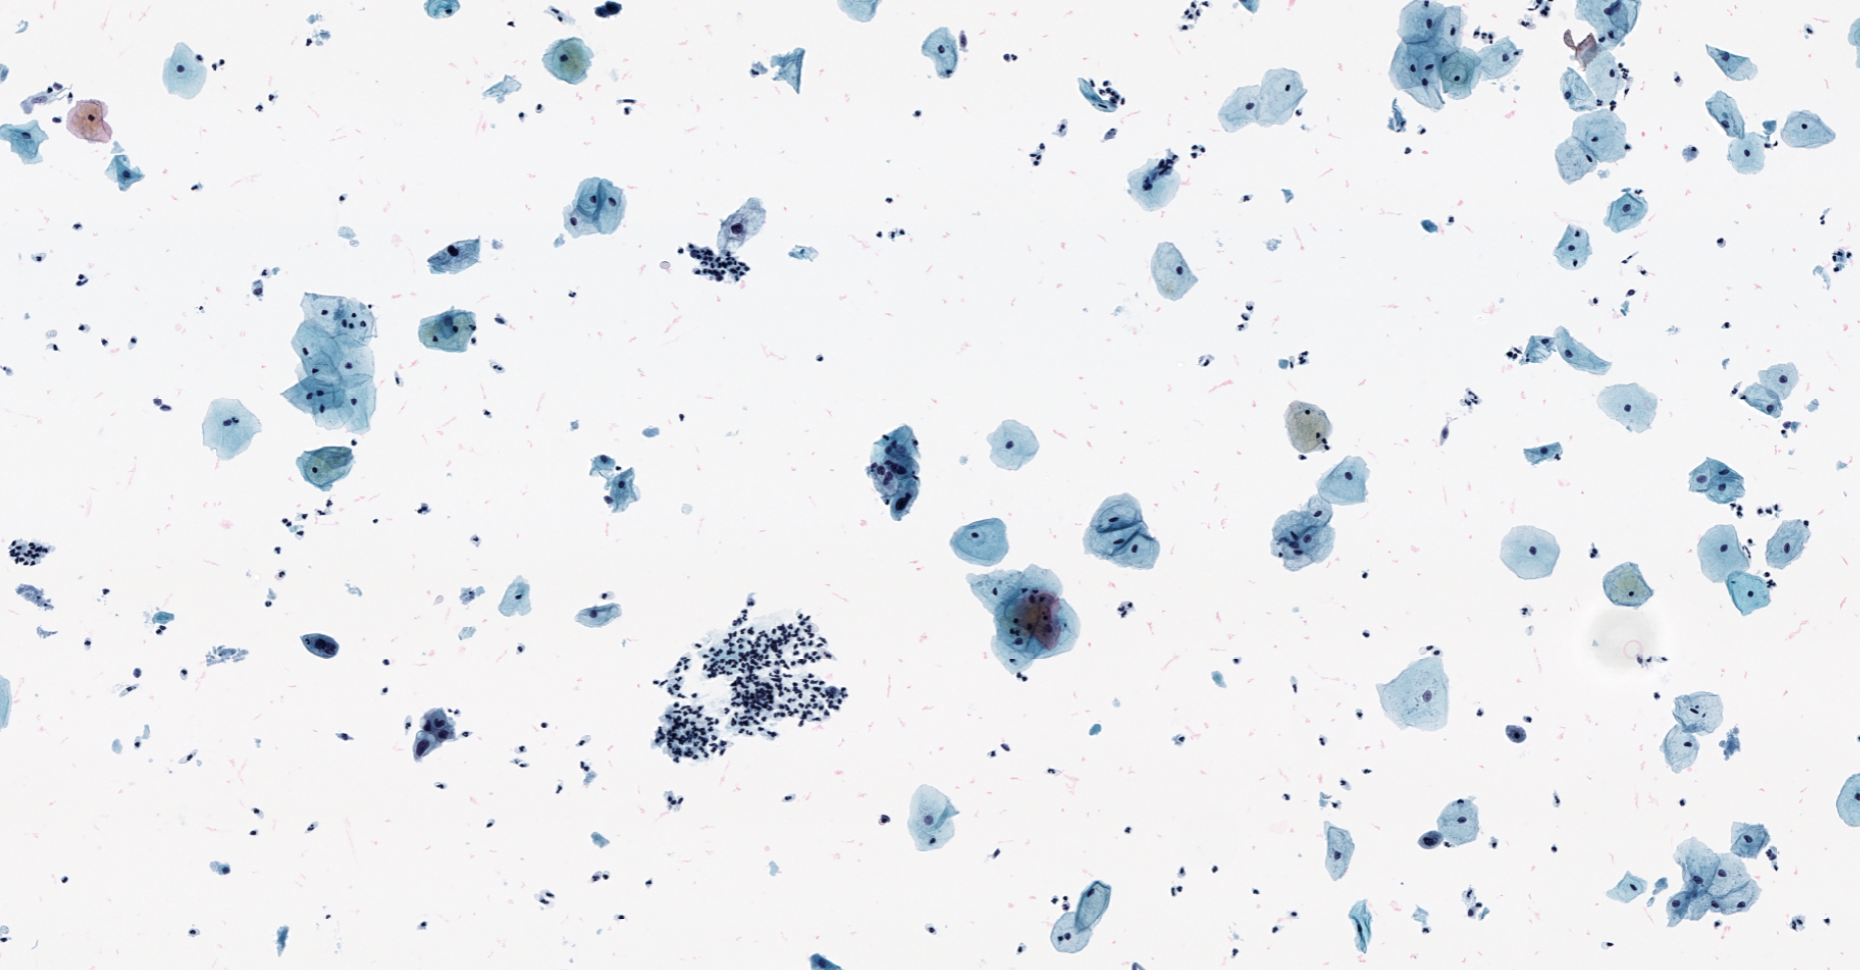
Papanicolaou-stained cervical cytology.
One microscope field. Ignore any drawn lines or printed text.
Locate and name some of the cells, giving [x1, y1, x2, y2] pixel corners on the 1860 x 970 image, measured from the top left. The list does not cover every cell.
- [869, 452, 933, 526]: ASC-H